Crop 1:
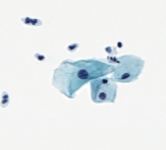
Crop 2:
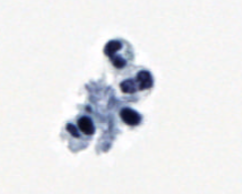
Papanicolaou-stained cervical cytology.
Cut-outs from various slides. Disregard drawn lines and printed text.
{"crop_1": "intermediate squamous cell(s)", "crop_2": "neutrophil(s)"}